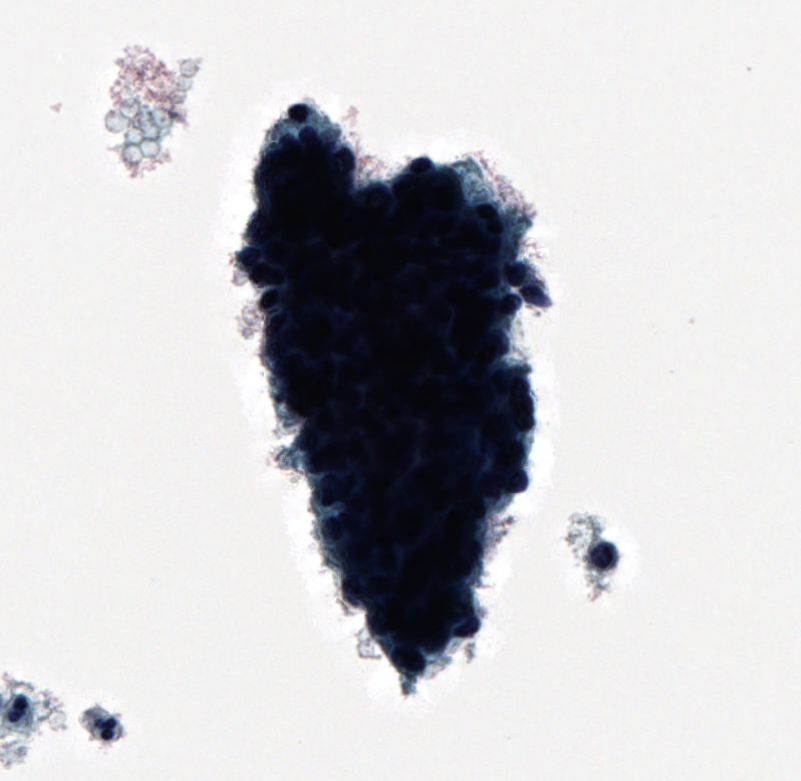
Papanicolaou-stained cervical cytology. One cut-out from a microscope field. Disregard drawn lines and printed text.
Read as atypical glandular cells, not otherwise specified (AGC-NOS).